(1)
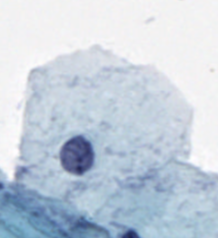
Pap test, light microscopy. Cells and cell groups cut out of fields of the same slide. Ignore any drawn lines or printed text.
This shows intermediate squamous cell(s).
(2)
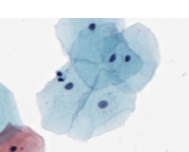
Interpretation: intermediate squamous cell(s).
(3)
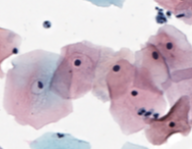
Superficial squamous cell(s).